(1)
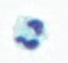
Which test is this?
Pap test, light microscopy.
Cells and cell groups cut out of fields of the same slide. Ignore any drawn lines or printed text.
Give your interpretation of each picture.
Read as neutrophil(s).
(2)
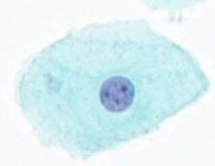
The finding here is intermediate squamous cell(s).
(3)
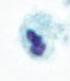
Read as neutrophil(s).
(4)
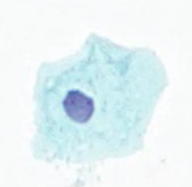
Interpretation: intermediate squamous cell(s).
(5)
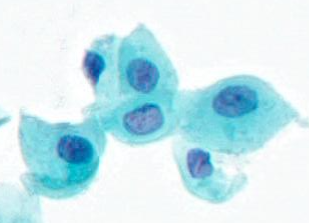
Squamous metaplasia.